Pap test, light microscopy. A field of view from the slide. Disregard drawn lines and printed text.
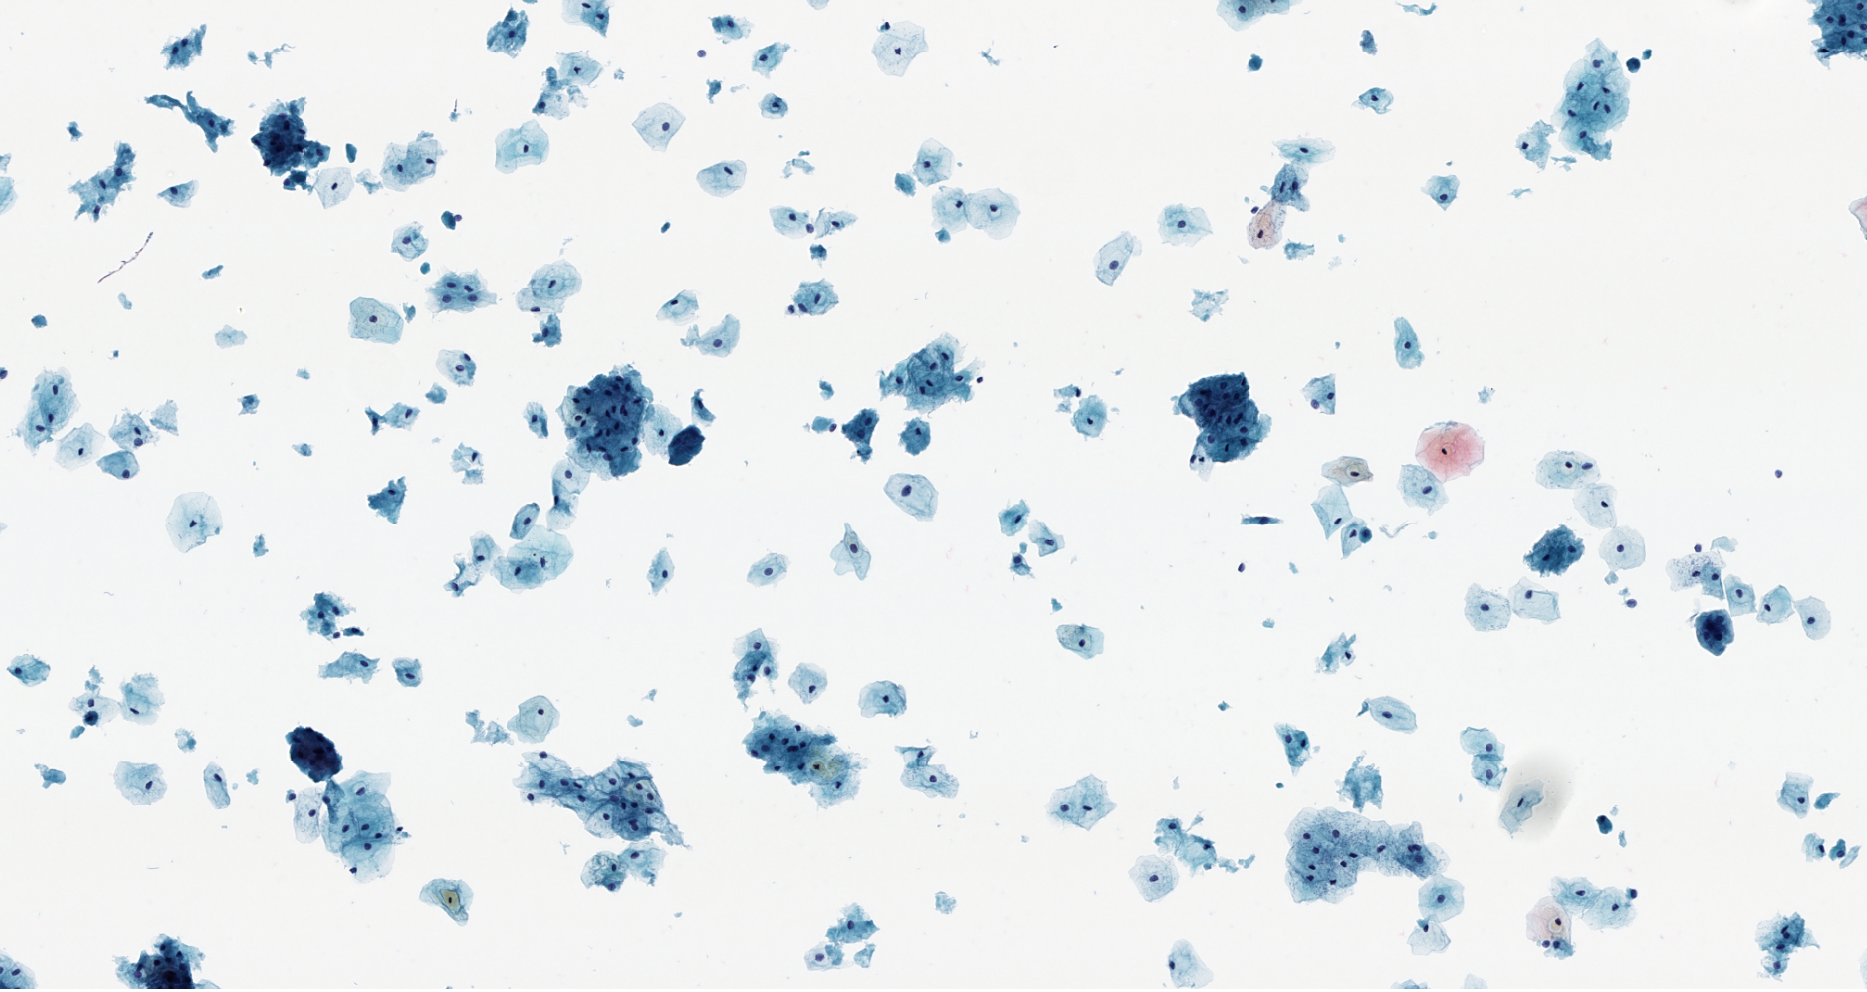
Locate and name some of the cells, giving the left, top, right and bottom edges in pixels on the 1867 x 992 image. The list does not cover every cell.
Fungal organisms morphologically consistent with Candida spp. at left=79, top=224, right=168, bottom=293
Intermediate squamous cell(s) at left=863, top=456, right=985, bottom=538
Superficial squamous cell(s) at left=909, top=103, right=1027, bottom=250
Superficial squamous cell(s) at left=1401, top=400, right=1506, bottom=492